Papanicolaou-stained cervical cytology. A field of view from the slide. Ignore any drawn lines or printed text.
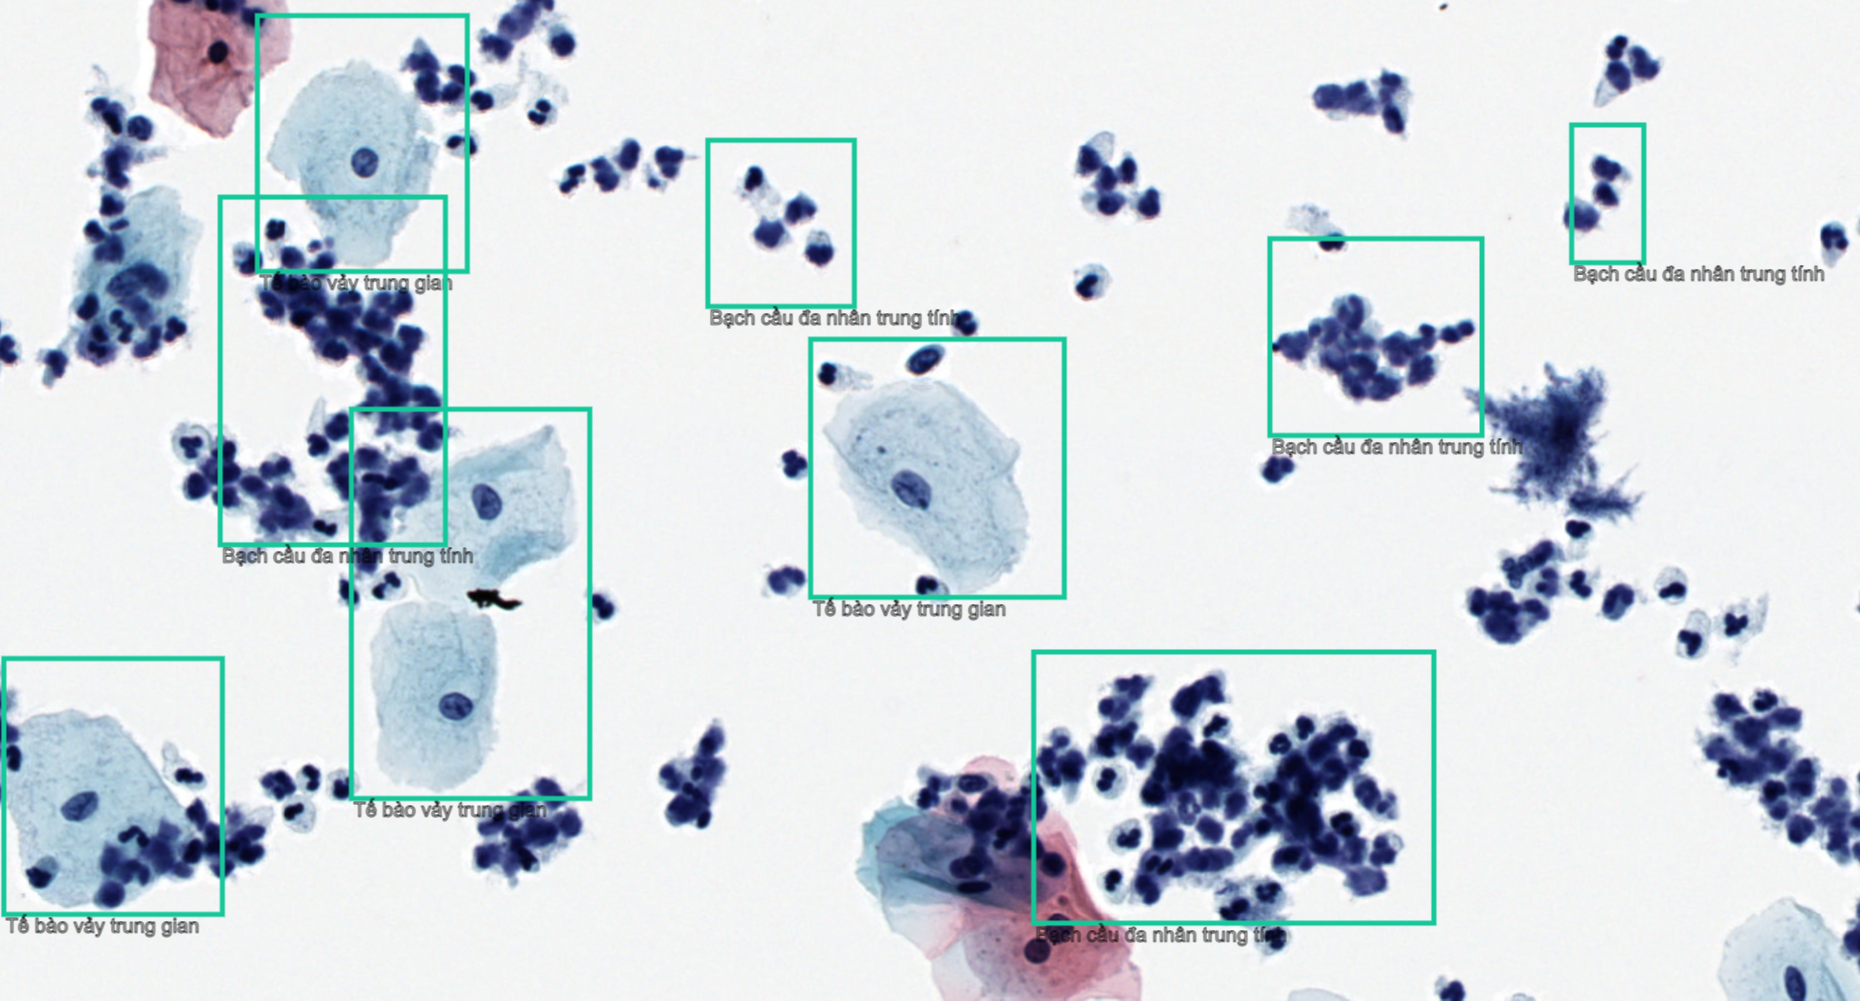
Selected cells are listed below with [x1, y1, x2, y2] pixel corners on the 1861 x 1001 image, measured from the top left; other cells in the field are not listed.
Intermediate squamous cell(s) at [4, 659, 223, 915]
Neutrophil(s) at [221, 198, 446, 545]
Intermediate squamous cell(s) at [352, 410, 590, 799]
Neutrophil(s) at [708, 141, 855, 307]
Intermediate squamous cell(s) at [811, 340, 1065, 598]
Neutrophil(s) at [1034, 652, 1434, 924]
Neutrophil(s) at [1270, 239, 1483, 436]
Neutrophil(s) at [1572, 125, 1644, 263]